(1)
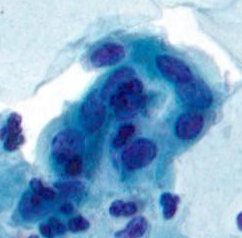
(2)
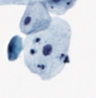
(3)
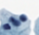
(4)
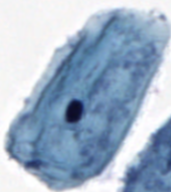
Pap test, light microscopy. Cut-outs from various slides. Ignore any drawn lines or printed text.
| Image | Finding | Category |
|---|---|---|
| 1 | squamous metaplasia | non-neoplastic finding |
| 2 | intermediate squamous cell(s) | normal cellular component |
| 3 | Trichomonas vaginalis | organism |
| 4 | superficial squamous cell(s) | normal cellular component |